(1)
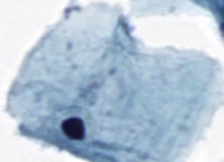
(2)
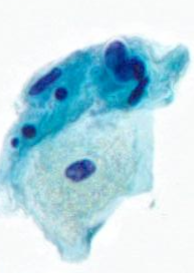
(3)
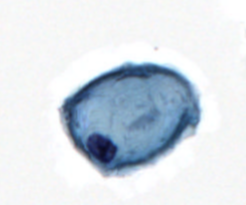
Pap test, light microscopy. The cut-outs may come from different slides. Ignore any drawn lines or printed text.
Image 1: superficial squamous cell(s)
Image 2: intermediate squamous cell(s)
Image 3: intermediate squamous cell(s)